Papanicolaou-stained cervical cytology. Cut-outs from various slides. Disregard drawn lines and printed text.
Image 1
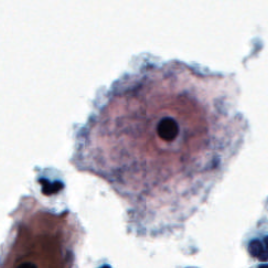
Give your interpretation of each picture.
Interpretation: shift in flora suggestive of bacterial vaginosis.
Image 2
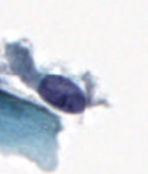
Read as endocervical glandular cell(s).
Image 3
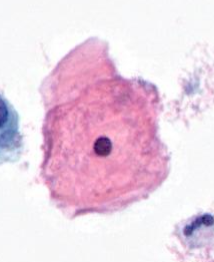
This shows superficial squamous cell(s).
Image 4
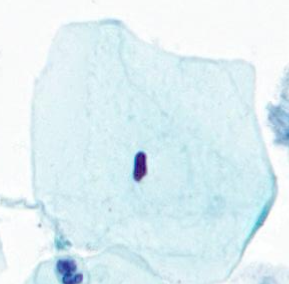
Interpretation: superficial squamous cell(s).